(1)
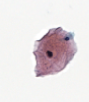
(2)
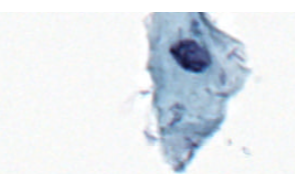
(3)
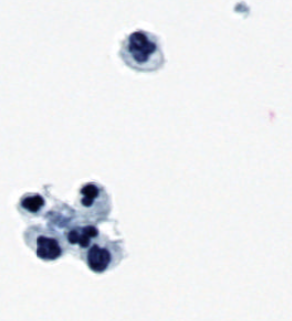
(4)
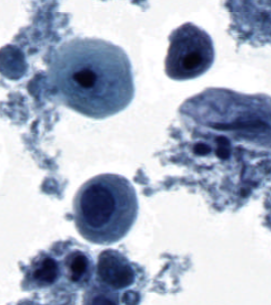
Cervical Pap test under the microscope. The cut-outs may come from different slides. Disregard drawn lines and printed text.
Image 1: superficial squamous cell(s)
Image 2: intermediate squamous cell(s)
Image 3: polymorphonuclear neutrophil(s)
Image 4: parabasal cell(s)